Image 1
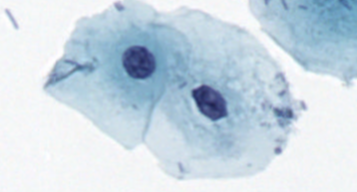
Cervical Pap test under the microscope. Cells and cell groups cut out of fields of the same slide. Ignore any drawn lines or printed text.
Intermediate squamous cell(s). Category: normal cellular component.
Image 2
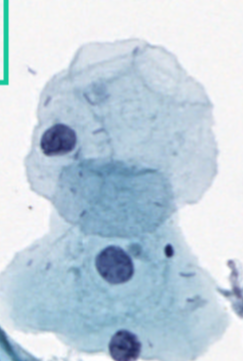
This shows intermediate squamous cell(s).
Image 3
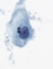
Seen here: squamous metaplasia (category: non-neoplastic finding).